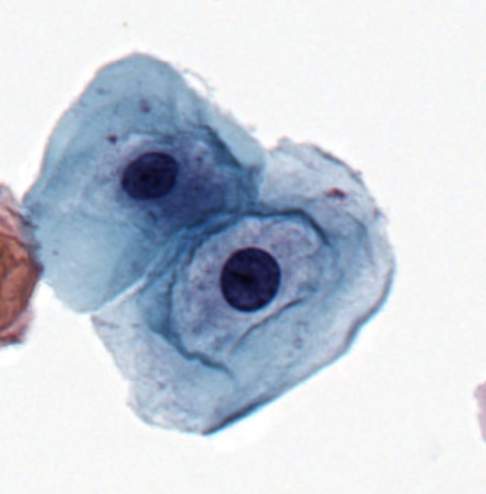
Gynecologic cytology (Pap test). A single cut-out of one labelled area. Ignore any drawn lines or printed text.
Finding: LSIL
Category: epithelial cell abnormality, squamous